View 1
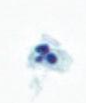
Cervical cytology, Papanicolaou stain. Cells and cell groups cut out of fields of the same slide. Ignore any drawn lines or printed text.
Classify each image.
The finding here is polymorphonuclear neutrophil(s).
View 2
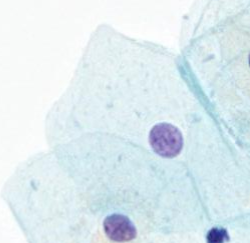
Read as intermediate squamous cell(s).
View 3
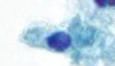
Intermediate squamous cell(s).
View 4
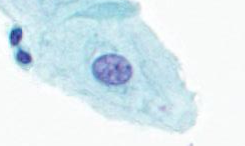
Intermediate squamous cell(s). Category: normal cellular component.